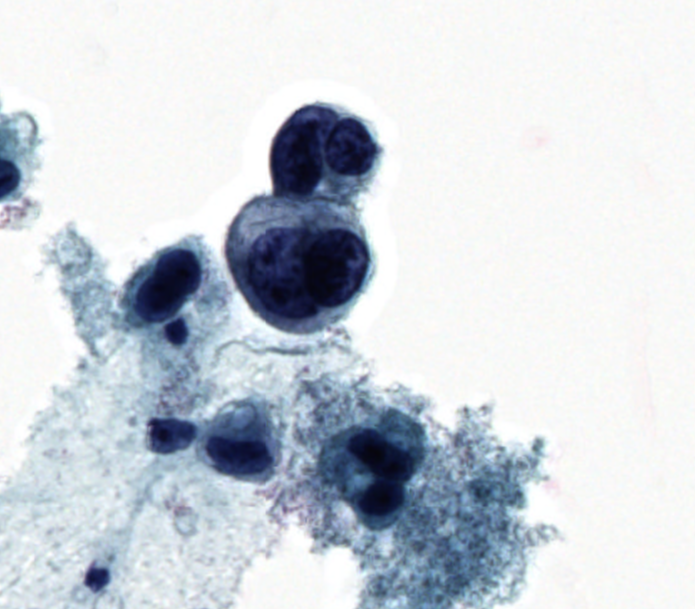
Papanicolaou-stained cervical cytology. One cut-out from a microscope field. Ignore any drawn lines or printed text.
Seen here: atypical endocervical cells, NOS (category: epithelial cell abnormality, glandular).